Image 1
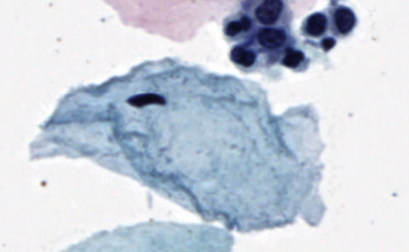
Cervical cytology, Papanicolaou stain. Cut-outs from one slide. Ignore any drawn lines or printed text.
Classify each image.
The finding here is superficial squamous cell(s).
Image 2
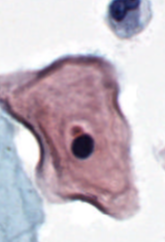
The finding here is superficial squamous cell(s).
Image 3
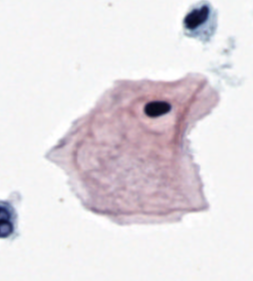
Read as superficial squamous cell(s).
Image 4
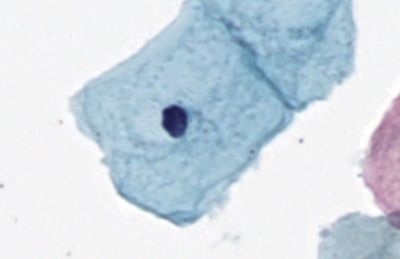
Interpretation: intermediate squamous cell(s).
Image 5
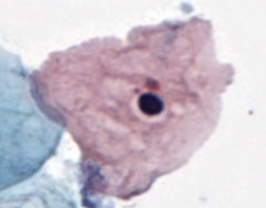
Interpretation: superficial squamous cell(s).